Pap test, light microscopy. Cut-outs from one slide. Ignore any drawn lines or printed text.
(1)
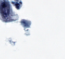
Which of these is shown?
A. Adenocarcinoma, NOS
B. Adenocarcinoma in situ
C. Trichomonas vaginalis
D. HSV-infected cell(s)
C. Trichomonas vaginalis
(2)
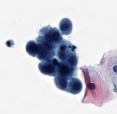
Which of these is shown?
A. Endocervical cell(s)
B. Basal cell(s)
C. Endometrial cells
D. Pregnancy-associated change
B. Basal cell(s)
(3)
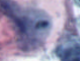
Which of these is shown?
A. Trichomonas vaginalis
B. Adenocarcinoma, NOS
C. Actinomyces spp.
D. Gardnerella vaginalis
A. Trichomonas vaginalis